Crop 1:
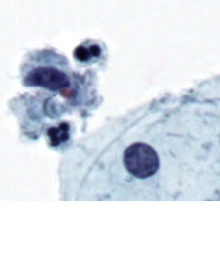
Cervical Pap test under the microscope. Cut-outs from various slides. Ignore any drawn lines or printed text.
Intermediate squamous cell(s). Category: normal cellular component.
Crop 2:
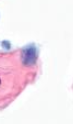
Read as Trichomonas vaginalis.
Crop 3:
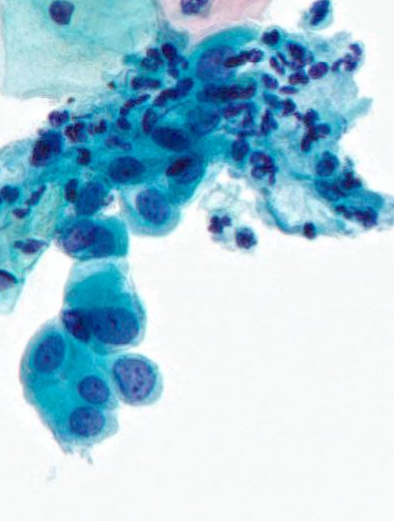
The finding here is squamous metaplasia.
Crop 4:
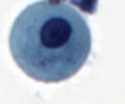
Seen here: parabasal cell(s) (category: normal cellular component).
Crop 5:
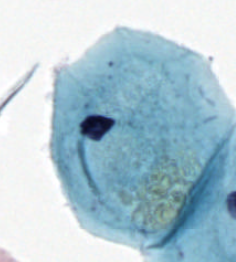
Superficial squamous cell(s).